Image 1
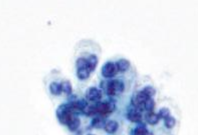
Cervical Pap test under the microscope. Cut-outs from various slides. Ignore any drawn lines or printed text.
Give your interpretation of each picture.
Neutrophil(s).
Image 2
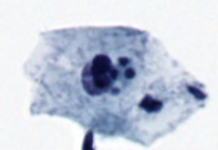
Intermediate squamous cell(s).